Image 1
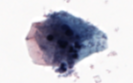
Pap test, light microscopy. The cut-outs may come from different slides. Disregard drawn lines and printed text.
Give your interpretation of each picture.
Interpretation: Gardnerella vaginalis.
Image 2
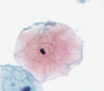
The finding here is superficial squamous cell(s).
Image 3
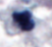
Interpretation: polymorphonuclear neutrophil(s).